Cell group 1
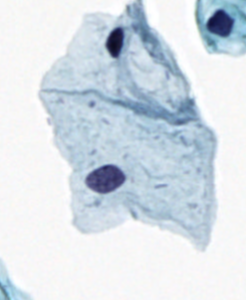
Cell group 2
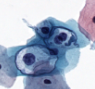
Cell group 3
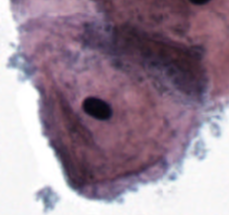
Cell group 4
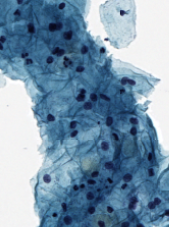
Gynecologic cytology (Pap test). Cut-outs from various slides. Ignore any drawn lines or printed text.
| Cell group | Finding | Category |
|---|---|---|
| 1 | intermediate squamous cell(s) | normal cellular component |
| 2 | low-grade squamous intraepithelial lesion (LSIL) | epithelial cell abnormality, squamous |
| 3 | superficial squamous cell(s) | normal cellular component |
| 4 | intermediate squamous cell(s) | normal cellular component |